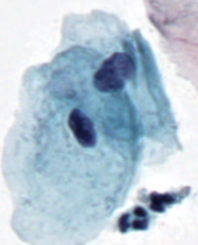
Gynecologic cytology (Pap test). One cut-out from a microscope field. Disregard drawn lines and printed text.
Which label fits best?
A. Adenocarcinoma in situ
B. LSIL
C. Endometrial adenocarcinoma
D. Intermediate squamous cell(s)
D. Intermediate squamous cell(s)